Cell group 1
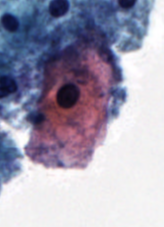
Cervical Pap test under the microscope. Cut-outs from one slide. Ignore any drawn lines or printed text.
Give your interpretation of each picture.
The finding here is superficial squamous cell(s).
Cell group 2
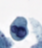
ASC-H.
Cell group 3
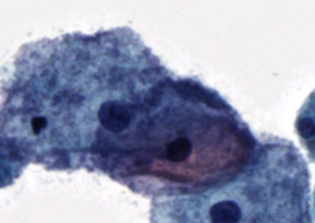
Read as Gardnerella vaginalis (shift in flora suggestive of bacterial vaginosis).
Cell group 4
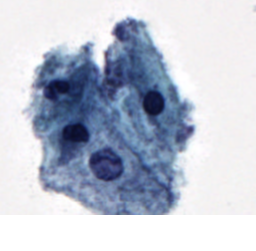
The finding here is intermediate squamous cell(s).
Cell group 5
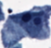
The finding here is LSIL.
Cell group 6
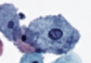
The finding here is atypical squamous cells of undetermined significance (ASC-US).
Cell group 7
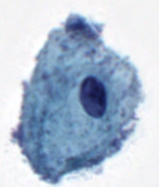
Seen here: intermediate squamous cell(s) (category: normal cellular component).
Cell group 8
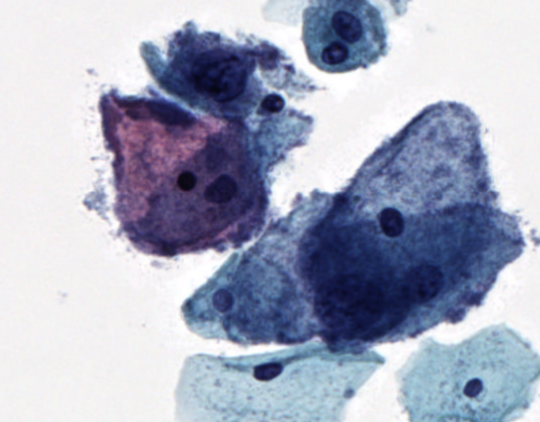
Read as Gardnerella vaginalis (shift in flora suggestive of bacterial vaginosis).